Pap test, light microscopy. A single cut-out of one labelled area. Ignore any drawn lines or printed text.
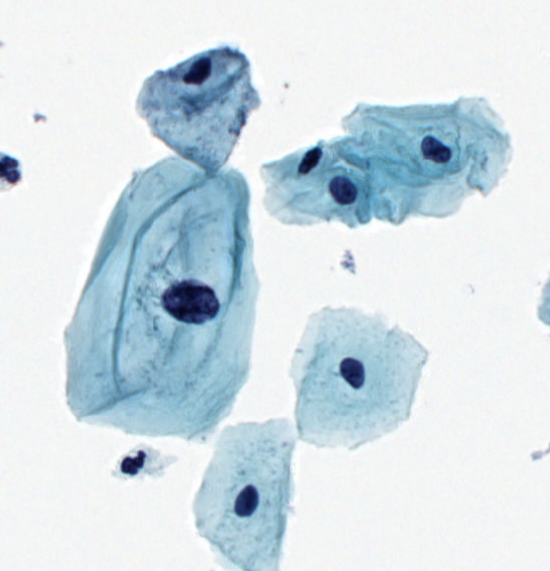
Finding: intermediate squamous cell(s)
Category: normal cellular component